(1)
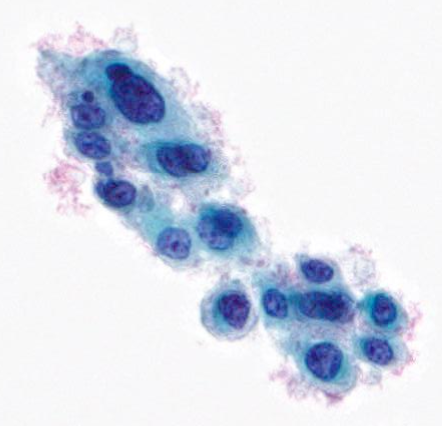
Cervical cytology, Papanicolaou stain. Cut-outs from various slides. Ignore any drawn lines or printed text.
Seen here: high-grade squamous intraepithelial lesion (HSIL) (category: epithelial cell abnormality, squamous).
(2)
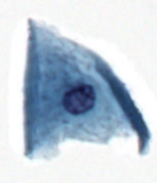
This shows intermediate squamous cell(s).
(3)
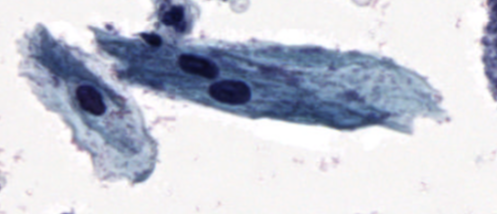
Seen here: superficial squamous cell(s) (category: normal cellular component).
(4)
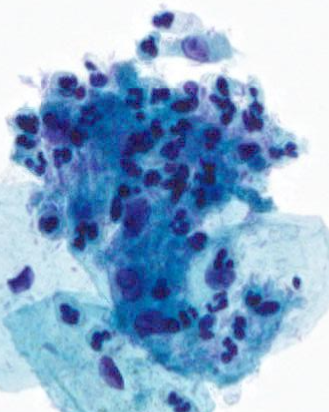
Interpretation: neutrophil(s).
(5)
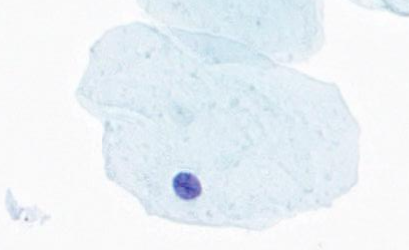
Read as superficial squamous cell(s).